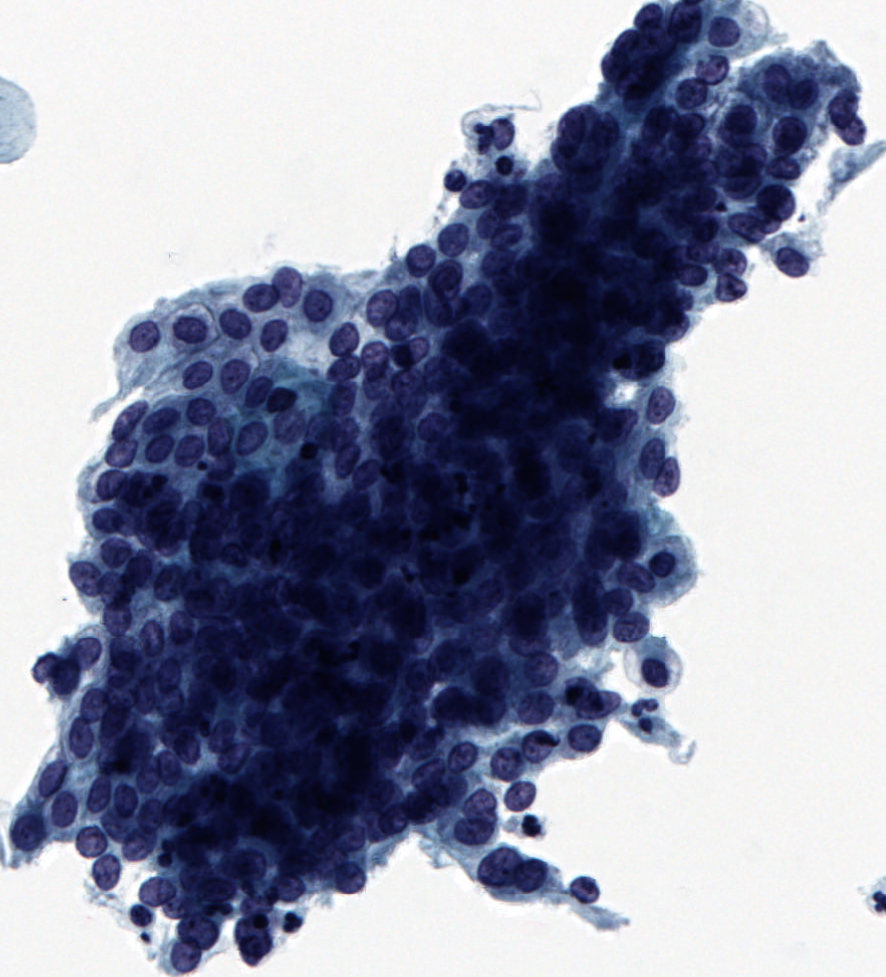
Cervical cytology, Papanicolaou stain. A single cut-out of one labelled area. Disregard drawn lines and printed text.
{"finding": "ASC-H", "category": "epithelial cell abnormality, squamous"}